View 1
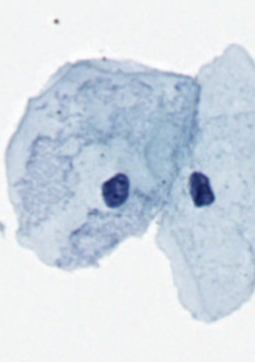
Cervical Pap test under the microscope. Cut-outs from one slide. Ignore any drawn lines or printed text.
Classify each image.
Read as superficial squamous cell(s).
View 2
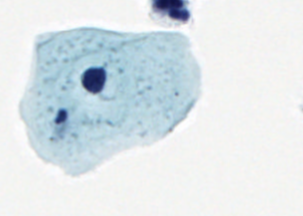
This shows superficial squamous cell(s).
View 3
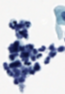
The finding here is neutrophil(s).
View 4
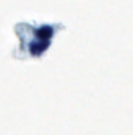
This shows neutrophil(s).
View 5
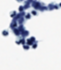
Read as neutrophil(s).
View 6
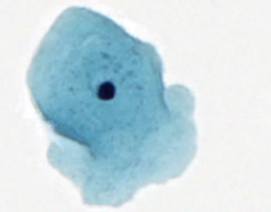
This shows superficial squamous cell(s).